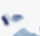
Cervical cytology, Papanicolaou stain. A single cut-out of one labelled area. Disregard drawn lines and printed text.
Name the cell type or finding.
This shows Trichomonas vaginalis.